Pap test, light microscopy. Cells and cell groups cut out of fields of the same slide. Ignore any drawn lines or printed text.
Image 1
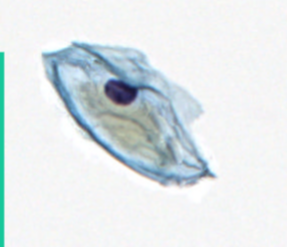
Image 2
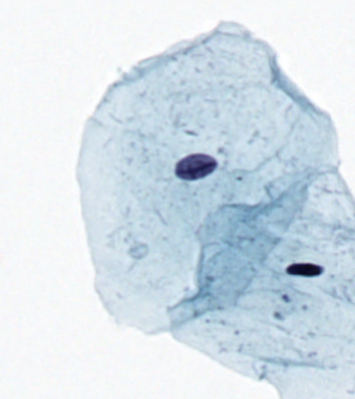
Image 1: intermediate squamous cell(s)
Image 2: intermediate squamous cell(s)